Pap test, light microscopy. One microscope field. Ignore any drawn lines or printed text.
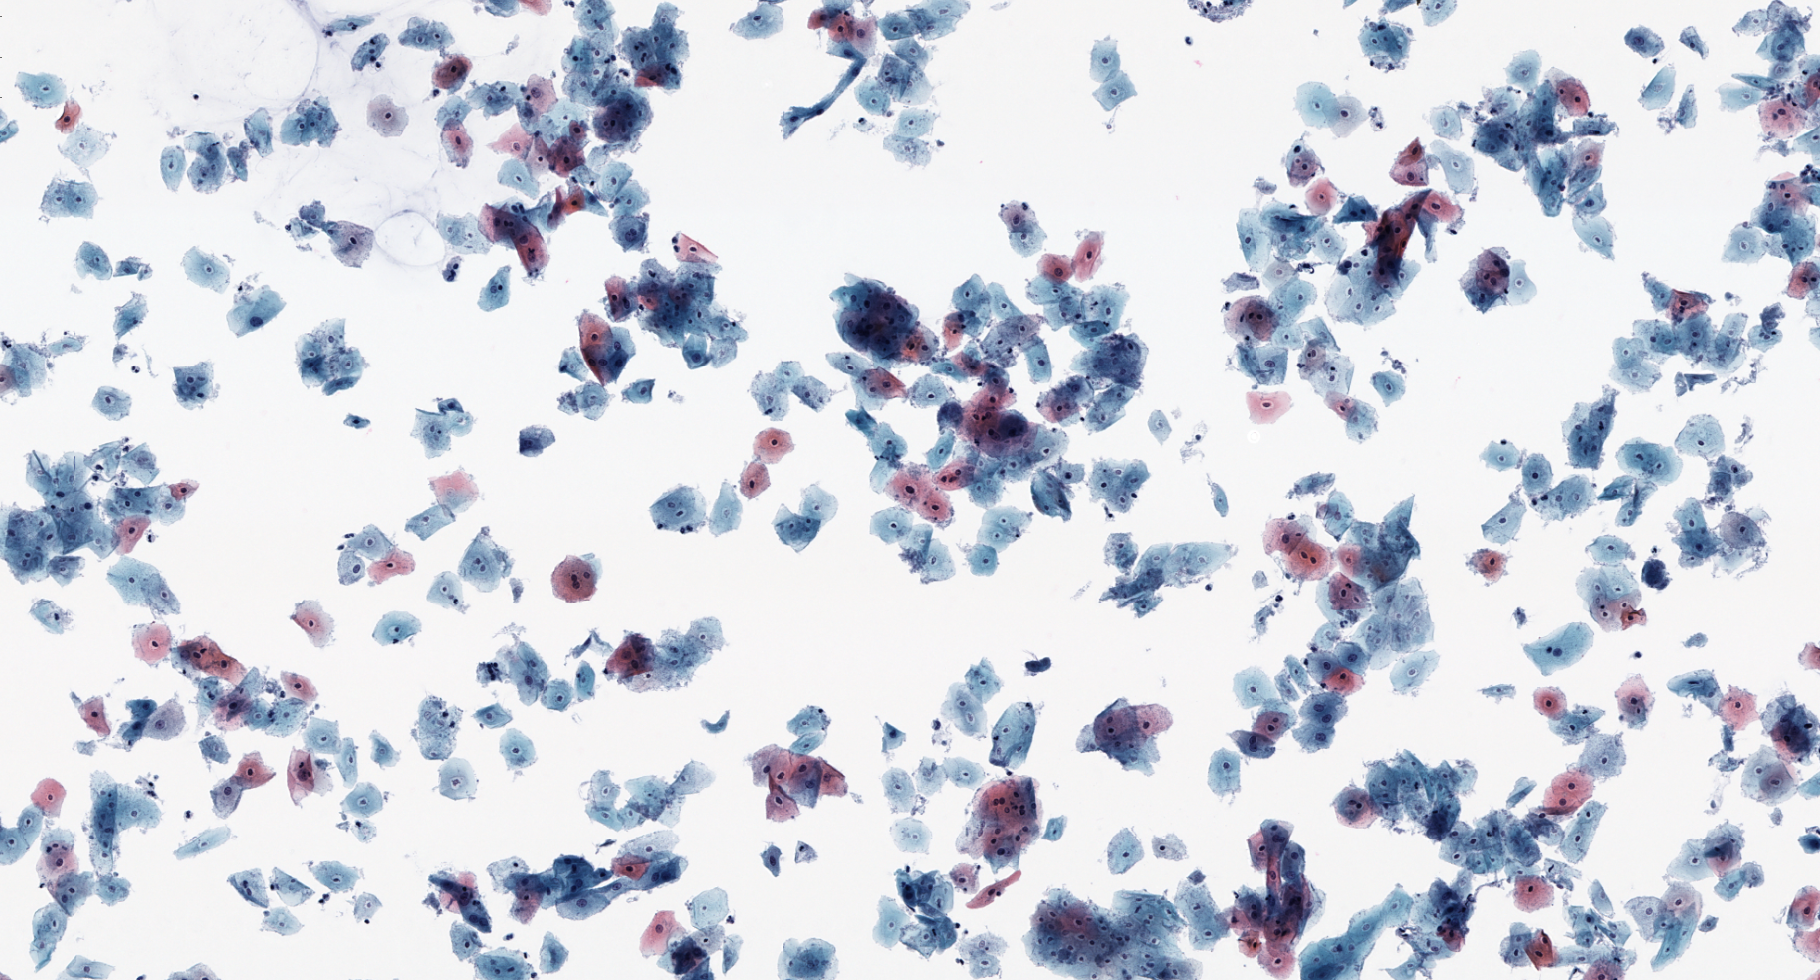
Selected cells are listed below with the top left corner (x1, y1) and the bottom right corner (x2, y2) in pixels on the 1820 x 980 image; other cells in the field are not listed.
- x1=317, y1=759, x2=413, y2=843: squamous cell(s) with a perinuclear halo
- x1=324, y1=771, x2=398, y2=832: squamous cell(s) with a perinuclear halo
- x1=416, y1=745, x2=499, y2=817: squamous cell(s) with a perinuclear halo
- x1=921, y1=678, x2=1007, y2=747: squamous cell(s) with a perinuclear halo
- x1=967, y1=492, x2=1040, y2=560: squamous cell(s) with a perinuclear halo
- x1=1231, y1=369, x2=1310, y2=438: squamous cell(s) with a perinuclear halo